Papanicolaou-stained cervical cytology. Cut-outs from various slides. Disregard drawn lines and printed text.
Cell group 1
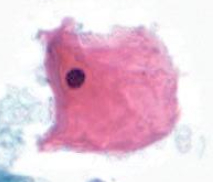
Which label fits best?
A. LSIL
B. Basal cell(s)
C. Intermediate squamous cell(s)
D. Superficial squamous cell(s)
D. Superficial squamous cell(s)
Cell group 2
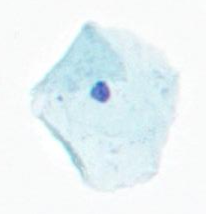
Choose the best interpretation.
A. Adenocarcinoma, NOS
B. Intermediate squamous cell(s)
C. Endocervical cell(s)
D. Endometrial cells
B. Intermediate squamous cell(s)
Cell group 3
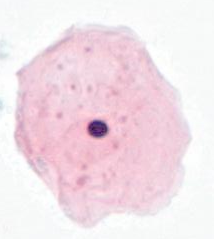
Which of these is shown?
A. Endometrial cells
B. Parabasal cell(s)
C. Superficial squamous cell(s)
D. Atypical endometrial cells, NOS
C. Superficial squamous cell(s)